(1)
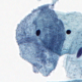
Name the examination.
Cervical Pap test under the microscope.
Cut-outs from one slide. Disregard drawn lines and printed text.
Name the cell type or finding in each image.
Read as shift in flora suggestive of bacterial vaginosis.
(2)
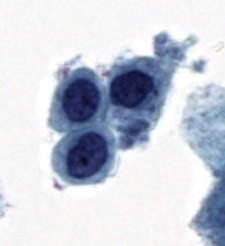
ASC-H. Category: epithelial cell abnormality, squamous.
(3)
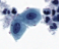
Squamous metaplasia.